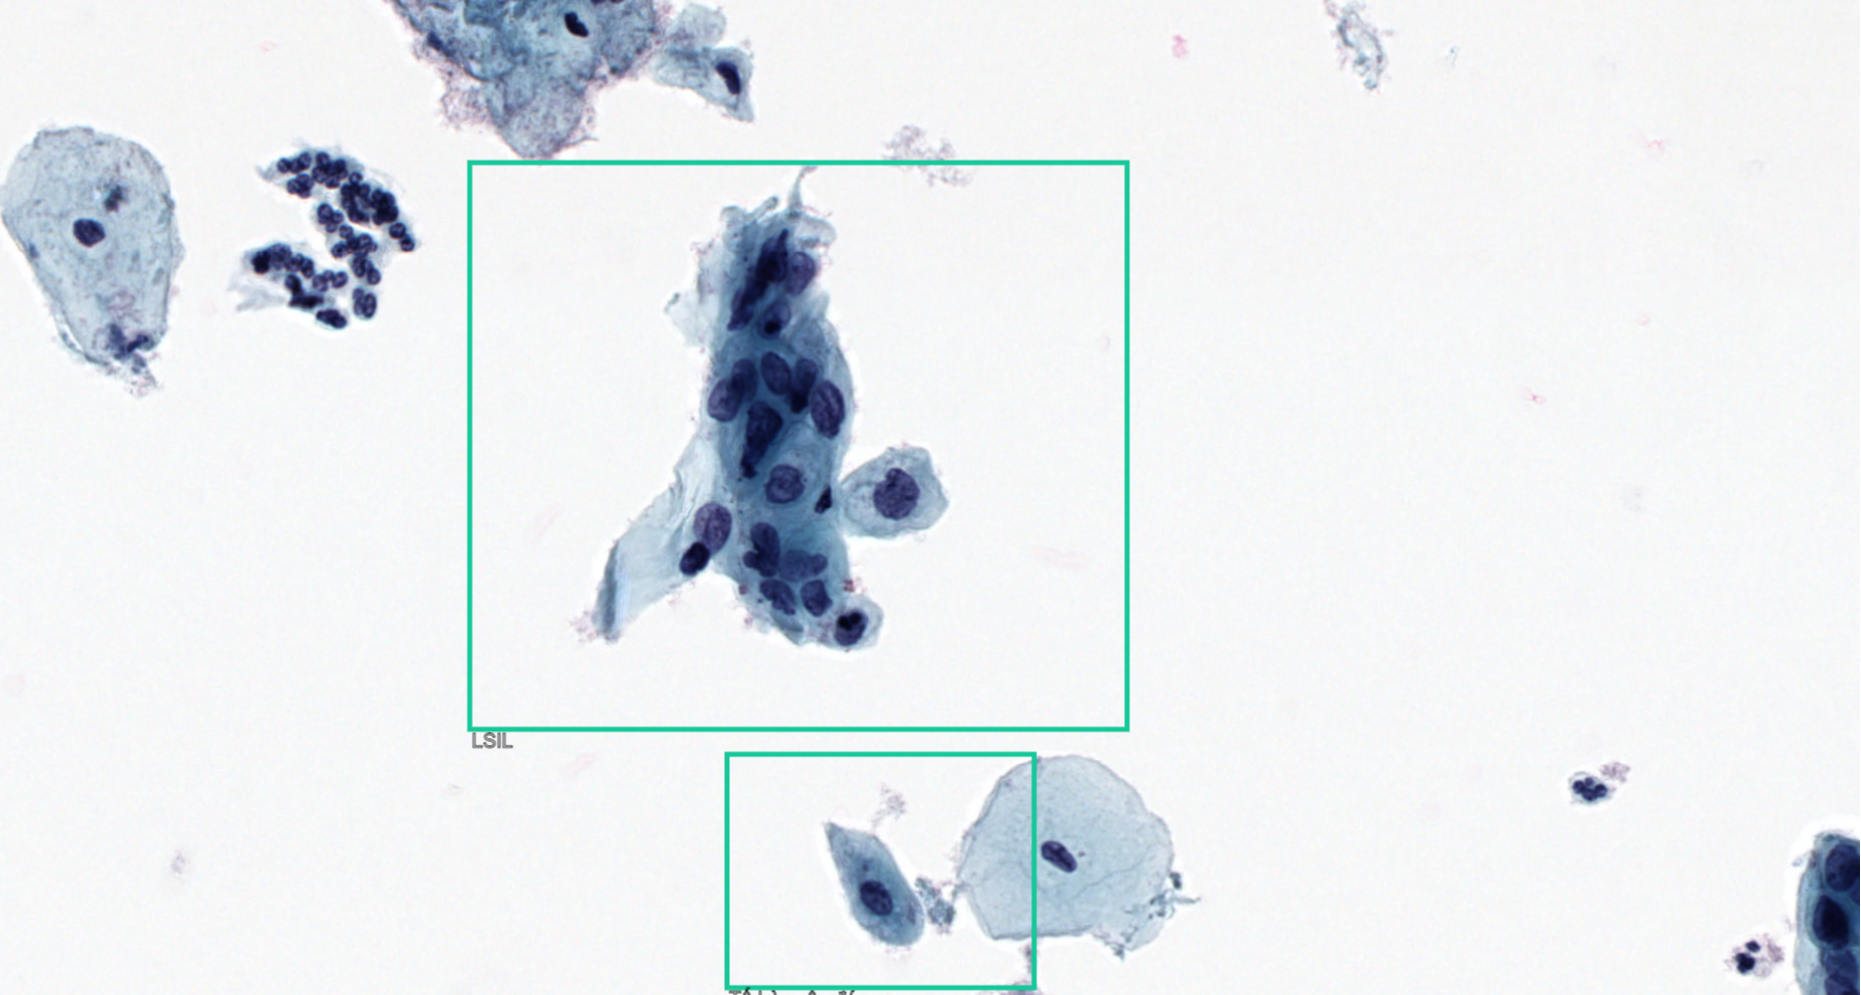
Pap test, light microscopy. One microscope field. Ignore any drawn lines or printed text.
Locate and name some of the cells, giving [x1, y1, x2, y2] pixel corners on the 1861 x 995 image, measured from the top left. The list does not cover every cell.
- [134, 79, 528, 388]: polymorphonuclear neutrophil(s)
- [470, 163, 1128, 730]: low-grade squamous intraepithelial lesion (LSIL)
- [728, 755, 1035, 988]: parabasal cell(s)